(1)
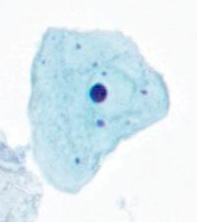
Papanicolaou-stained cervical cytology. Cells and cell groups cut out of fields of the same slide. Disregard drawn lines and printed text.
Superficial squamous cell(s).
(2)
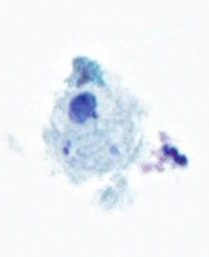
The finding here is intermediate squamous cell(s).
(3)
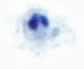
The finding here is polymorphonuclear neutrophil(s).
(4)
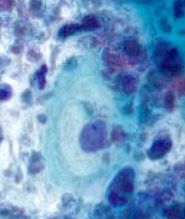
ASC-US.
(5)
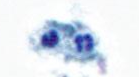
Polymorphonuclear neutrophil(s).
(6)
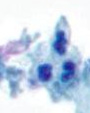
The finding here is polymorphonuclear neutrophil(s).